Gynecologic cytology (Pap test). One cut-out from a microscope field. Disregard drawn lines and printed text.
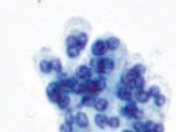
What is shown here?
Neutrophil(s).